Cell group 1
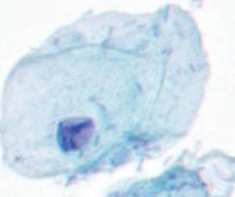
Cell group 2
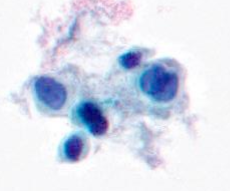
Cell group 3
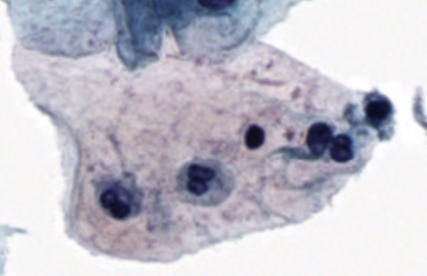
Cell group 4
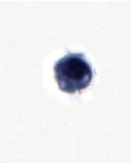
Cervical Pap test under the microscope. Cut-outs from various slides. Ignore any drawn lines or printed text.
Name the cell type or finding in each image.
Cell group 1: intermediate squamous cell(s)
Cell group 2: LSIL
Cell group 3: superficial squamous cell(s)
Cell group 4: atypical squamous cells, cannot exclude HSIL (ASC-H)